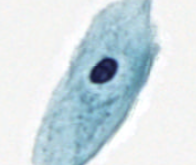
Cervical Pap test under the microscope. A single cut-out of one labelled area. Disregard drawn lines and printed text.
Seen here: squamous cell(s) with repair (category: non-neoplastic finding).